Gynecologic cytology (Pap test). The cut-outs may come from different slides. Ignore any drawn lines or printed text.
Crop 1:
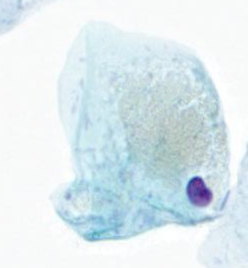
ASC-US. Category: epithelial cell abnormality, squamous.
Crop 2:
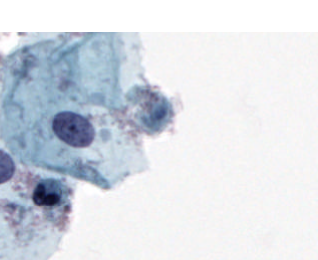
Read as Trichomonas vaginalis.
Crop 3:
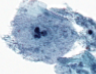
Read as shift in flora suggestive of bacterial vaginosis.
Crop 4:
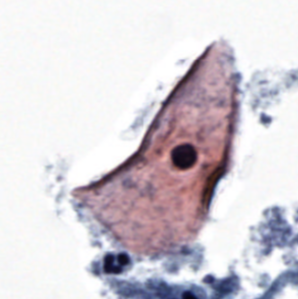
This shows superficial squamous cell(s).